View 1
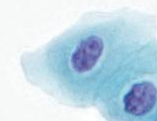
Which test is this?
Cervical Pap test under the microscope.
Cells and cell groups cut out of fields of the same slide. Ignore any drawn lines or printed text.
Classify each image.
Interpretation: intermediate squamous cell(s).
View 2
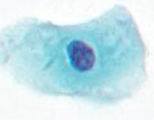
Read as intermediate squamous cell(s).